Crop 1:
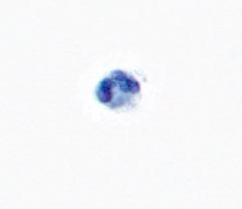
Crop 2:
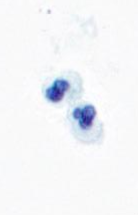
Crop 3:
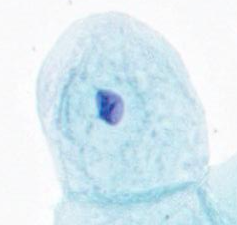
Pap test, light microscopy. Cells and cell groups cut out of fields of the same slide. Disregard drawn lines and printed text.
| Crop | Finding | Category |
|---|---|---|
| 1 | polymorphonuclear neutrophil(s) | - |
| 2 | polymorphonuclear neutrophil(s) | - |
| 3 | intermediate squamous cell(s) | normal cellular component |